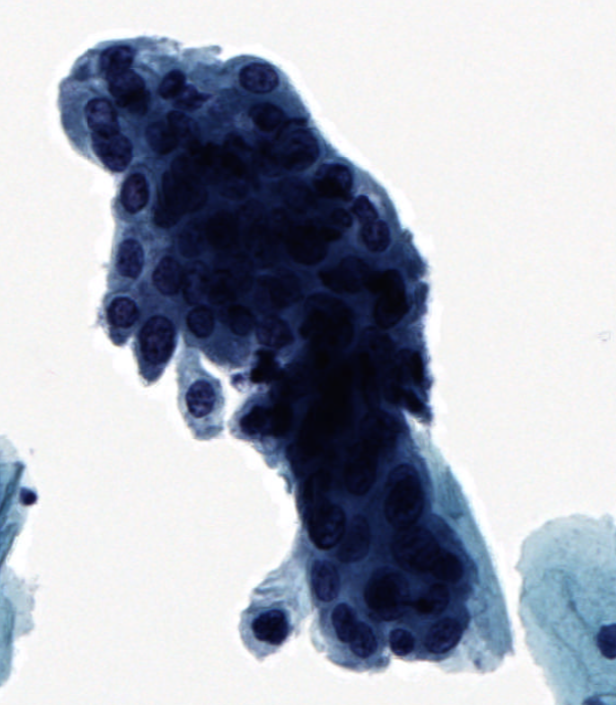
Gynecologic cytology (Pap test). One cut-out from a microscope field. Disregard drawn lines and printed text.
This shows ASC-H.